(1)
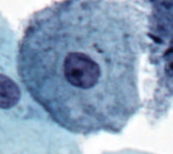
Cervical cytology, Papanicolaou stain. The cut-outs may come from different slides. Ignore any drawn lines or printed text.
Read as intermediate squamous cell(s).
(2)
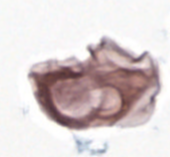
Seen here: keratotic change (category: non-neoplastic finding).
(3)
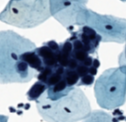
The finding here is adenocarcinoma in situ.
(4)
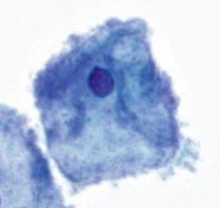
Interpretation: Gardnerella vaginalis.
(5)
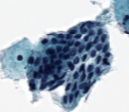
Seen here: endocervical cell(s) (category: normal cellular component).